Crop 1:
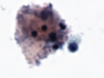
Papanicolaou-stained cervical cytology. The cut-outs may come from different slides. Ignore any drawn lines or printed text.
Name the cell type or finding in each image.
Read as Gardnerella vaginalis (shift in flora suggestive of bacterial vaginosis).
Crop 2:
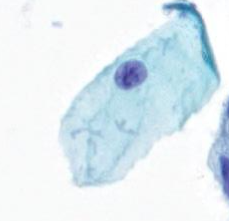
Interpretation: intermediate squamous cell(s).
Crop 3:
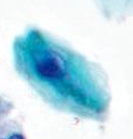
Read as squamous metaplasia.
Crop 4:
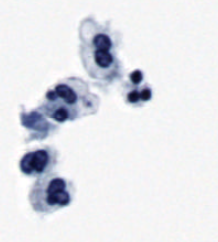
Interpretation: neutrophil(s).
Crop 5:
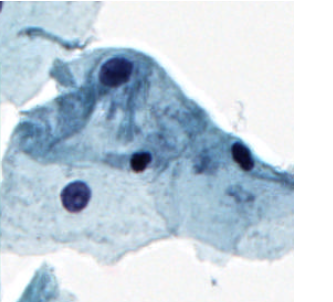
Seen here: intermediate squamous cell(s) (category: normal cellular component).
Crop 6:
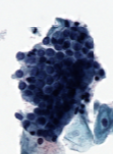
This shows endocervical cell(s).